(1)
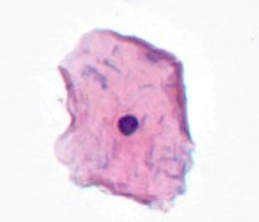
Gynecologic cytology (Pap test).
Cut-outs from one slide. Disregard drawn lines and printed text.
Finding: superficial squamous cell(s)
Category: normal cellular component
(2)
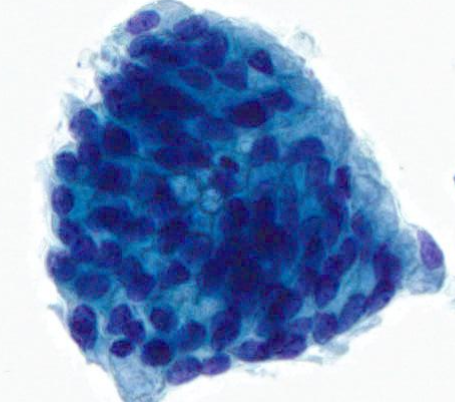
Finding: endocervical glandular cell(s)
Category: normal cellular component
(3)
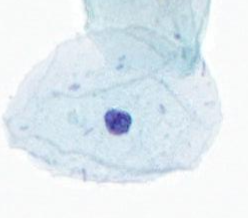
Finding: intermediate squamous cell(s)
Category: normal cellular component
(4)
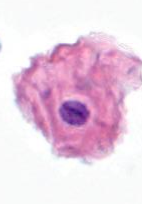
Finding: superficial squamous cell(s)
Category: normal cellular component